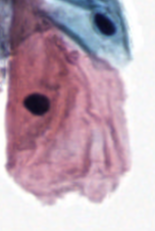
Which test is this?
Gynecologic cytology (Pap test).
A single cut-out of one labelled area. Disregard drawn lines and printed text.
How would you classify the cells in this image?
Read as superficial squamous cell(s).